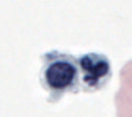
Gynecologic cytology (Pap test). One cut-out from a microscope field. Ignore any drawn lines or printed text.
{"finding": "neutrophil(s)"}